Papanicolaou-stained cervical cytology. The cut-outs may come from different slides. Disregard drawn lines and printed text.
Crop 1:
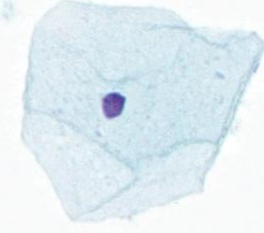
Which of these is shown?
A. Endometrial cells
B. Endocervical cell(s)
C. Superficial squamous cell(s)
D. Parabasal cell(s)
C. Superficial squamous cell(s)
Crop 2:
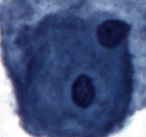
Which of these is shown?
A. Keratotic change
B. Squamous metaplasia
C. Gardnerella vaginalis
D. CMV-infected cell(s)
C. Gardnerella vaginalis
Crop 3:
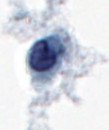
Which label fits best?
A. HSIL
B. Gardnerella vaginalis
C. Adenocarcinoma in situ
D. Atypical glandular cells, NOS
A. HSIL